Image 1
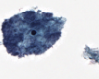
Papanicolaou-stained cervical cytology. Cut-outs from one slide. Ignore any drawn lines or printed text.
Finding: Gardnerella vaginalis
Category: organism
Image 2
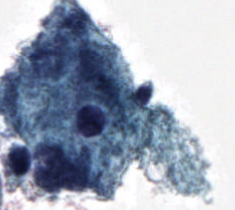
Finding: superficial squamous cell(s)
Category: normal cellular component